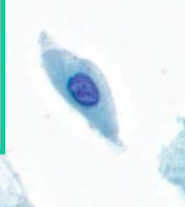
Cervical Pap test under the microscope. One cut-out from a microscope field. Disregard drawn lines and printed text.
Finding: squamous metaplasia
Category: non-neoplastic finding